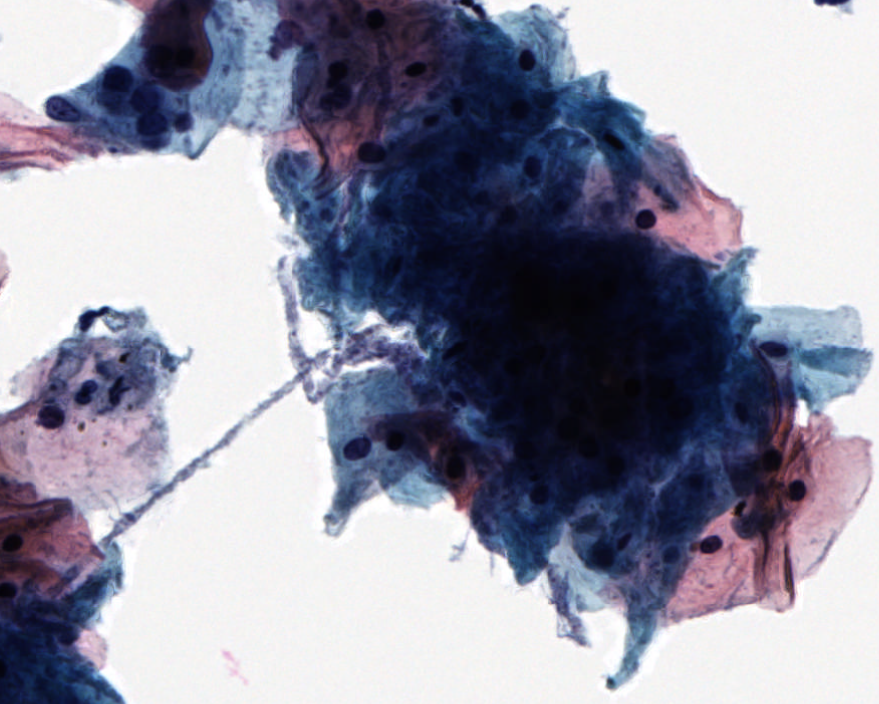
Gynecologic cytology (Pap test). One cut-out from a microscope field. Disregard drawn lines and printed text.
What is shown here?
Interpretation: fungal organisms morphologically consistent with Candida spp.